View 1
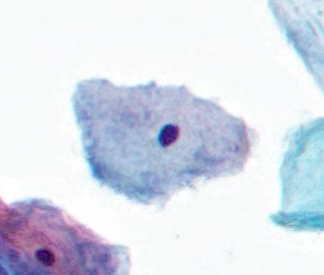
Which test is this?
Papanicolaou-stained cervical cytology.
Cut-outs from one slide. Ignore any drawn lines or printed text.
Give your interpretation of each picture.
Seen here: superficial squamous cell(s) (category: normal cellular component).
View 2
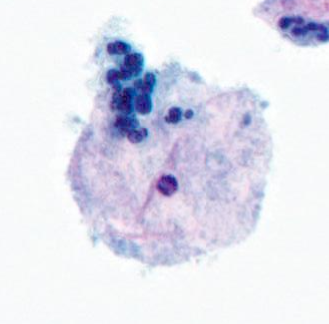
This shows shift in flora suggestive of bacterial vaginosis.
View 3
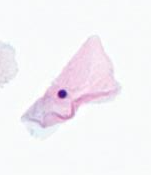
Seen here: superficial squamous cell(s) (category: normal cellular component).